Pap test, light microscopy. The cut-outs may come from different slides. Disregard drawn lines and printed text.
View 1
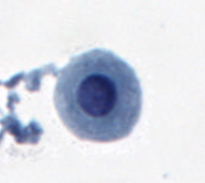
The finding here is parabasal cell(s).
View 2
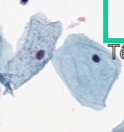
Read as intermediate squamous cell(s).
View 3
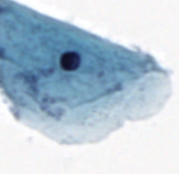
This shows superficial squamous cell(s).
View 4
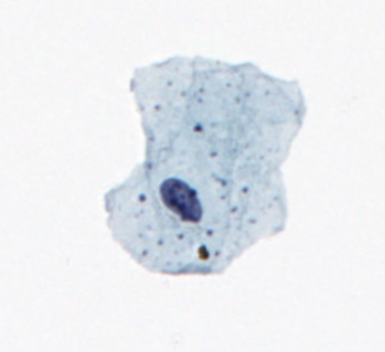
Seen here: intermediate squamous cell(s) (category: normal cellular component).
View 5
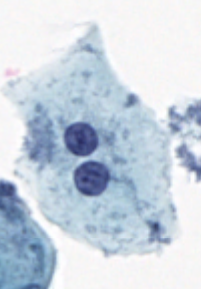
Intermediate squamous cell(s).